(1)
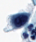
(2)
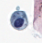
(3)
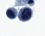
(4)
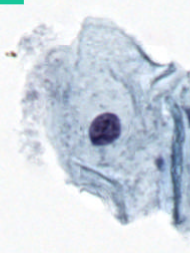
Cervical cytology, Papanicolaou stain.
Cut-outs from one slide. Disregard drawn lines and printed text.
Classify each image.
Image 1: HSIL
Image 2: parabasal cell(s)
Image 3: HSIL
Image 4: superficial squamous cell(s)